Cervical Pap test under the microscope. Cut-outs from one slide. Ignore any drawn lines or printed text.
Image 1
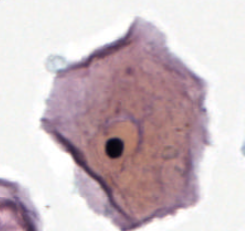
Interpretation: superficial squamous cell(s).
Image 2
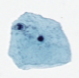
This shows superficial squamous cell(s).